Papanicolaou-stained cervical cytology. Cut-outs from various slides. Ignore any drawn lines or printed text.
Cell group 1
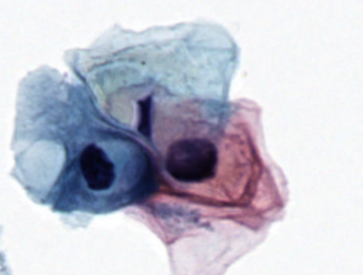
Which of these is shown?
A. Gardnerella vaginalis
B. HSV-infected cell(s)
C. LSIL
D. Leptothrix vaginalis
C. LSIL
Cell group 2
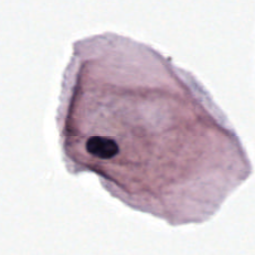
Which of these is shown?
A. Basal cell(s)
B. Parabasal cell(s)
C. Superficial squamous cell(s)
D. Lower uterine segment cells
C. Superficial squamous cell(s)